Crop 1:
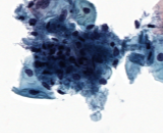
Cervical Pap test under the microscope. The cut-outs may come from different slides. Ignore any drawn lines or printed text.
{"finding": "neutrophil(s)"}
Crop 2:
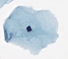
{"finding": "intermediate squamous cell(s)", "category": "normal cellular component"}
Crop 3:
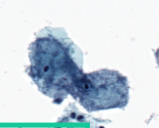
{"finding": "Gardnerella vaginalis", "category": "organism"}
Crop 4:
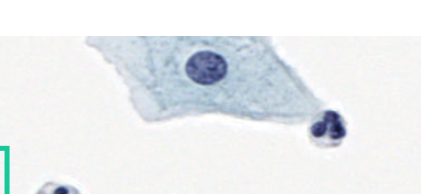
{"finding": "intermediate squamous cell(s)", "category": "normal cellular component"}
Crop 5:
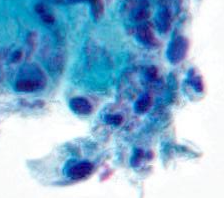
{"finding": "HSIL", "category": "epithelial cell abnormality, squamous"}
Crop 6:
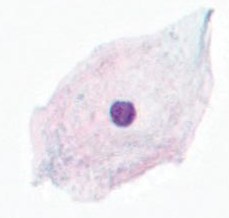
{"finding": "superficial squamous cell(s)", "category": "normal cellular component"}